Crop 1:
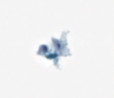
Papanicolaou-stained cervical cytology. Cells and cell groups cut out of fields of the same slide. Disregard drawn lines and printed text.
Finding: Trichomonas vaginalis
Category: organism
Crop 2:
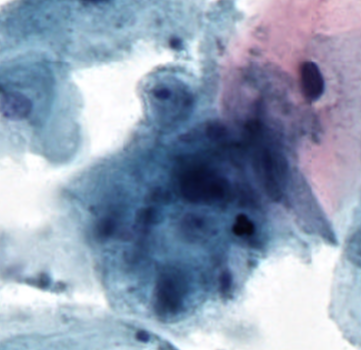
Finding: Trichomonas vaginalis
Category: organism
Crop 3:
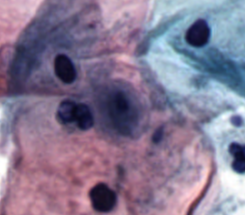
Finding: Trichomonas vaginalis
Category: organism
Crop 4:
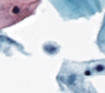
Finding: Trichomonas vaginalis
Category: organism
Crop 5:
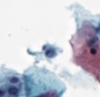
Finding: Trichomonas vaginalis
Category: organism